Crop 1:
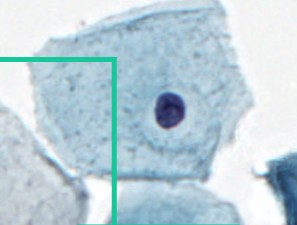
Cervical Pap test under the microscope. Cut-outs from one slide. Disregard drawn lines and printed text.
Interpretation: intermediate squamous cell(s).
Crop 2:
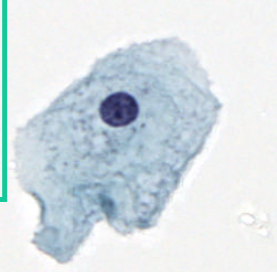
Interpretation: intermediate squamous cell(s).
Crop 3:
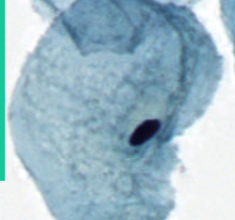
Read as intermediate squamous cell(s).
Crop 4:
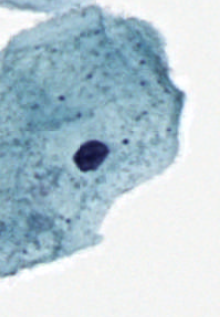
Intermediate squamous cell(s). Category: normal cellular component.
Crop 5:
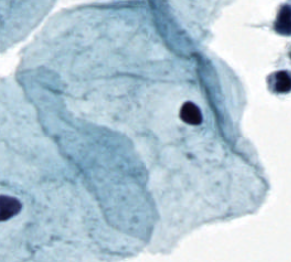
Seen here: intermediate squamous cell(s) (category: normal cellular component).
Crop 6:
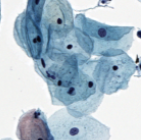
The finding here is intermediate squamous cell(s).